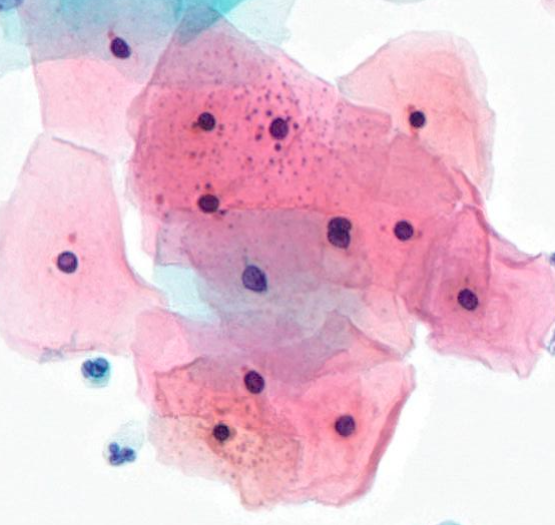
Cervical cytology, Papanicolaou stain.
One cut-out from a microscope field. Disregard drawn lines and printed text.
Read as superficial squamous cell(s).